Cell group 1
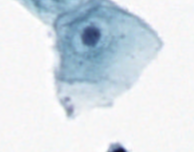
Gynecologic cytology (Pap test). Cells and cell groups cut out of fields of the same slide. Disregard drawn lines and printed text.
Finding: squamous cell(s) with a perinuclear halo
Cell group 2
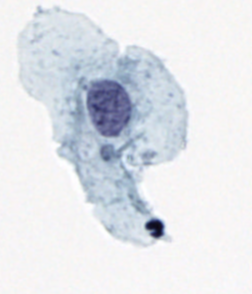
Finding: intermediate squamous cell(s)
Category: normal cellular component
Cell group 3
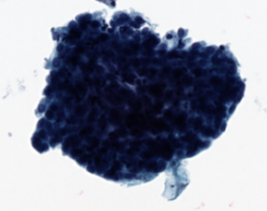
Finding: endometrial cells
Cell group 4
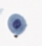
Finding: parabasal cell(s)
Category: normal cellular component
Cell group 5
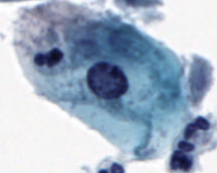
Finding: intermediate squamous cell(s)
Category: normal cellular component
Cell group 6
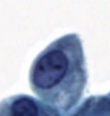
Finding: squamous metaplasia
Category: non-neoplastic finding